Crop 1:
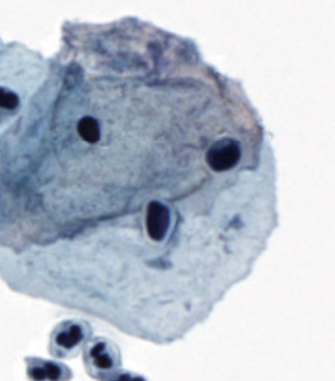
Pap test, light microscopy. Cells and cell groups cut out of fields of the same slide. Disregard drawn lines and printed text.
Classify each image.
Read as superficial squamous cell(s).
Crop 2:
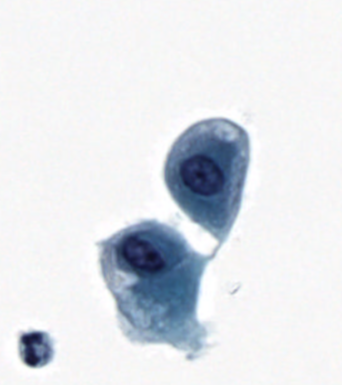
Interpretation: squamous metaplasia.
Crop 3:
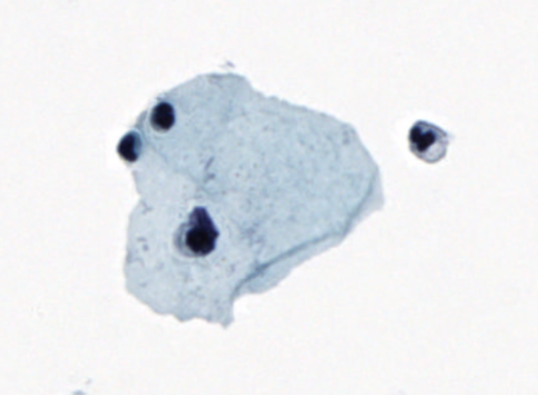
The finding here is superficial squamous cell(s).
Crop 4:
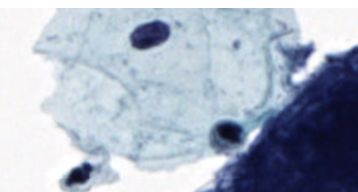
Seen here: intermediate squamous cell(s) (category: normal cellular component).